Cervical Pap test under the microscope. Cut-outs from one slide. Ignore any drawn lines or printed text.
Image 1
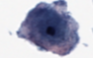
{"finding": "Gardnerella vaginalis", "category": "organism"}
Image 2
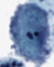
{"finding": "Gardnerella vaginalis", "category": "organism"}
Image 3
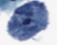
{"finding": "Gardnerella vaginalis", "category": "organism"}